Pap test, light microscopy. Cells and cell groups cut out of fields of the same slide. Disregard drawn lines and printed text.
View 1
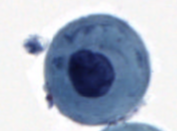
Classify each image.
Squamous cell(s) with repair.
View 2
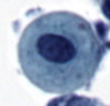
Interpretation: parabasal cell(s).
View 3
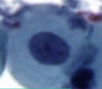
Parabasal cell(s). Category: normal cellular component.